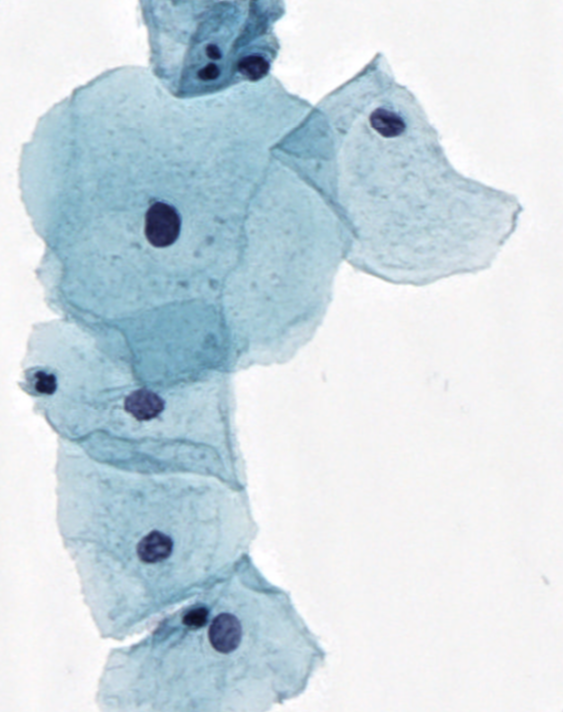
Gynecologic cytology (Pap test).
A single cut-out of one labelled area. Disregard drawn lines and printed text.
Read as intermediate squamous cell(s).